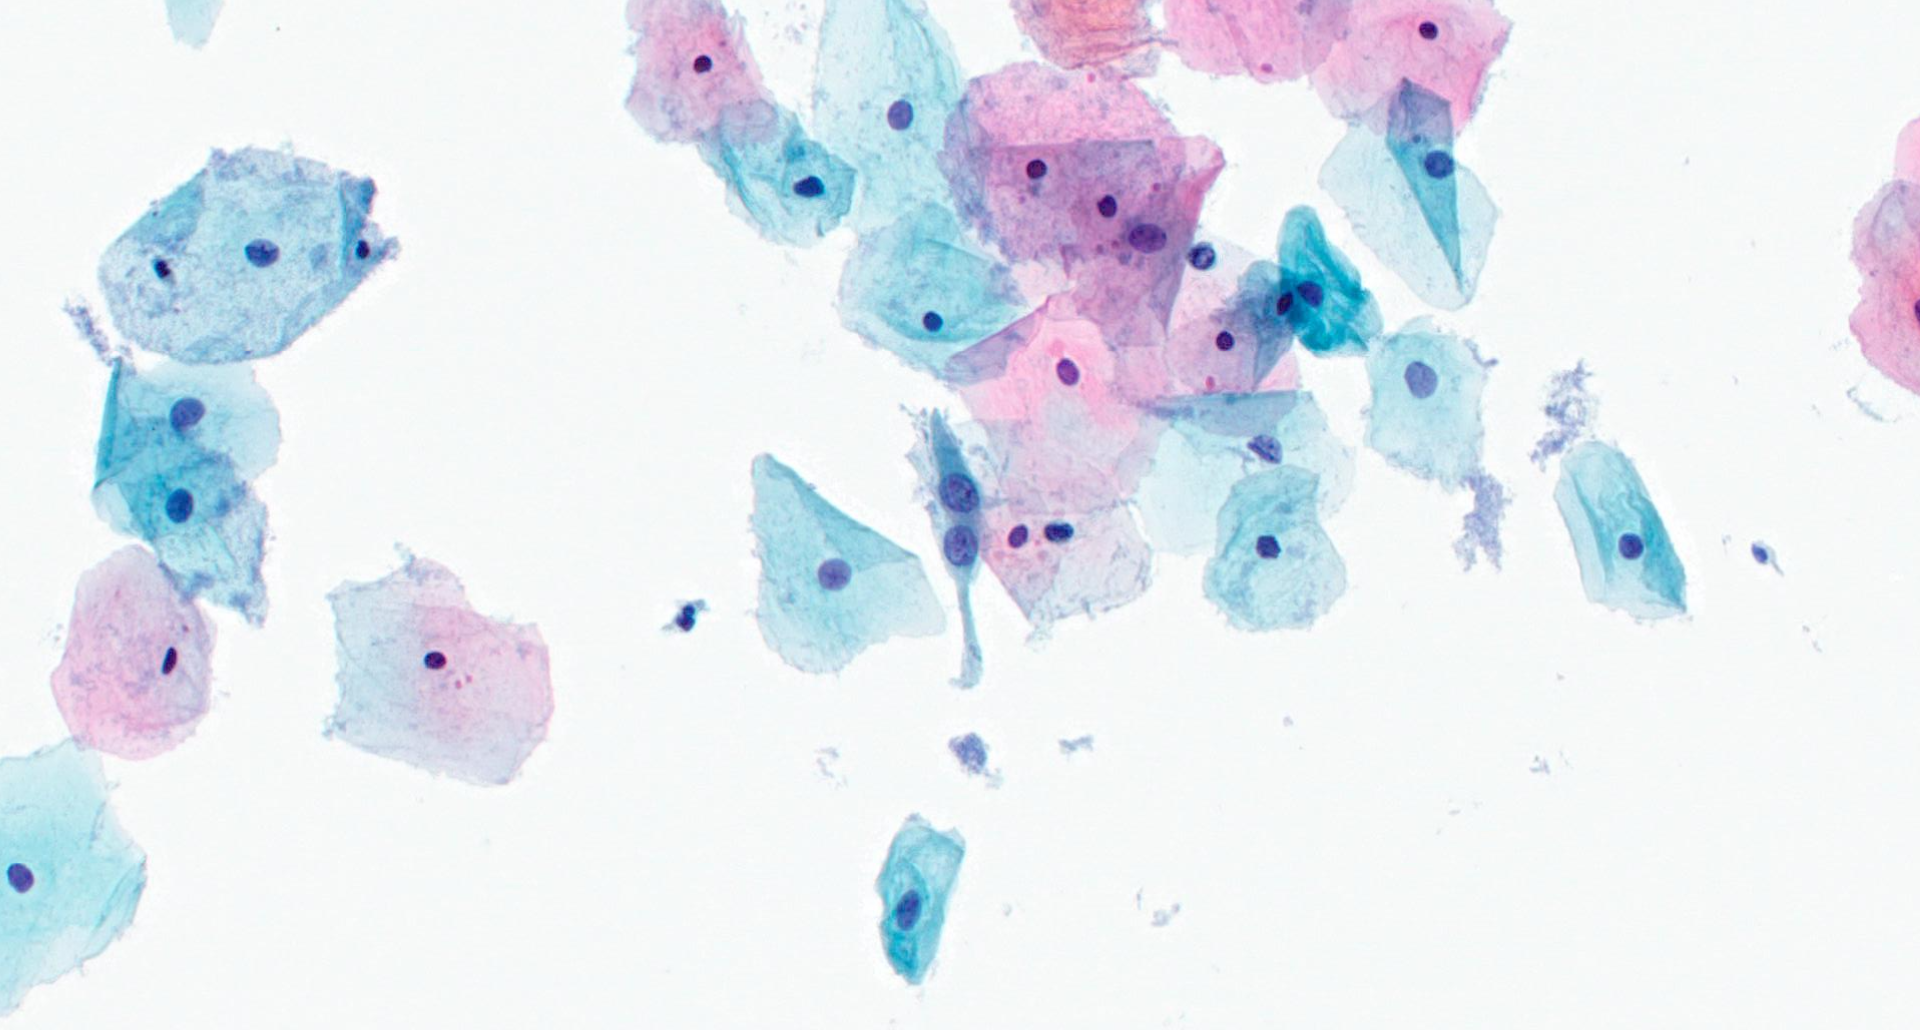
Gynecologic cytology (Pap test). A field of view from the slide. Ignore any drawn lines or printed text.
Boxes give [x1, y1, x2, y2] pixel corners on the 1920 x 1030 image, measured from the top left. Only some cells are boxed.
1. Intermediate squamous cell(s): [54, 128, 392, 633]
2. Intermediate squamous cell(s): [1311, 72, 1527, 322]
3. Intermediate squamous cell(s): [1347, 313, 1511, 498]
4. Intermediate squamous cell(s): [1541, 430, 1705, 629]